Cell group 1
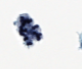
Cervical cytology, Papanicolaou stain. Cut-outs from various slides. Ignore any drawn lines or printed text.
Finding: polymorphonuclear neutrophil(s)
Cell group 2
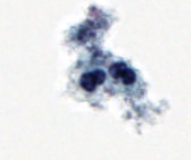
Finding: polymorphonuclear neutrophil(s)